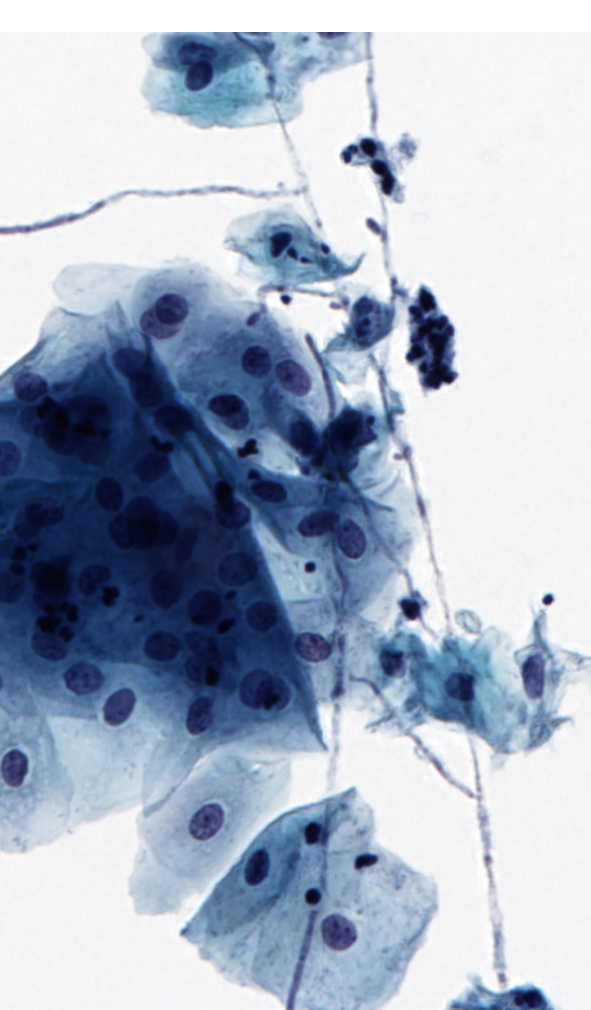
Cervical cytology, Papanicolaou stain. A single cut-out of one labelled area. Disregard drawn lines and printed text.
Finding: fungal organisms morphologically consistent with Candida spp.
Category: organism